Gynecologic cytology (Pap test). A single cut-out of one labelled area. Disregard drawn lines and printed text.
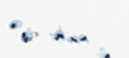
Finding: neutrophil(s)